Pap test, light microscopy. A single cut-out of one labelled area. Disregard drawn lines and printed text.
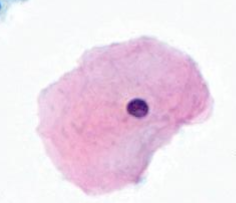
The finding here is superficial squamous cell(s).